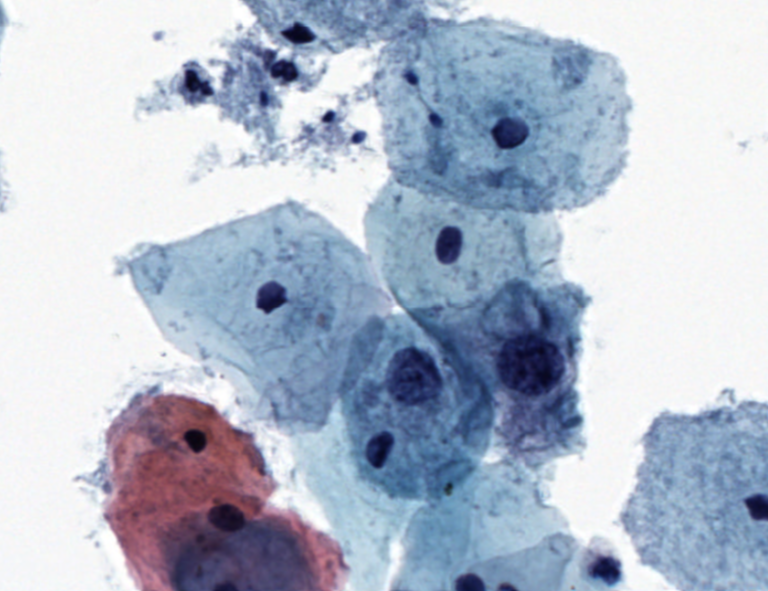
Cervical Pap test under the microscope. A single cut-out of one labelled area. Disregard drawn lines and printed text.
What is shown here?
The finding here is ASC-US.